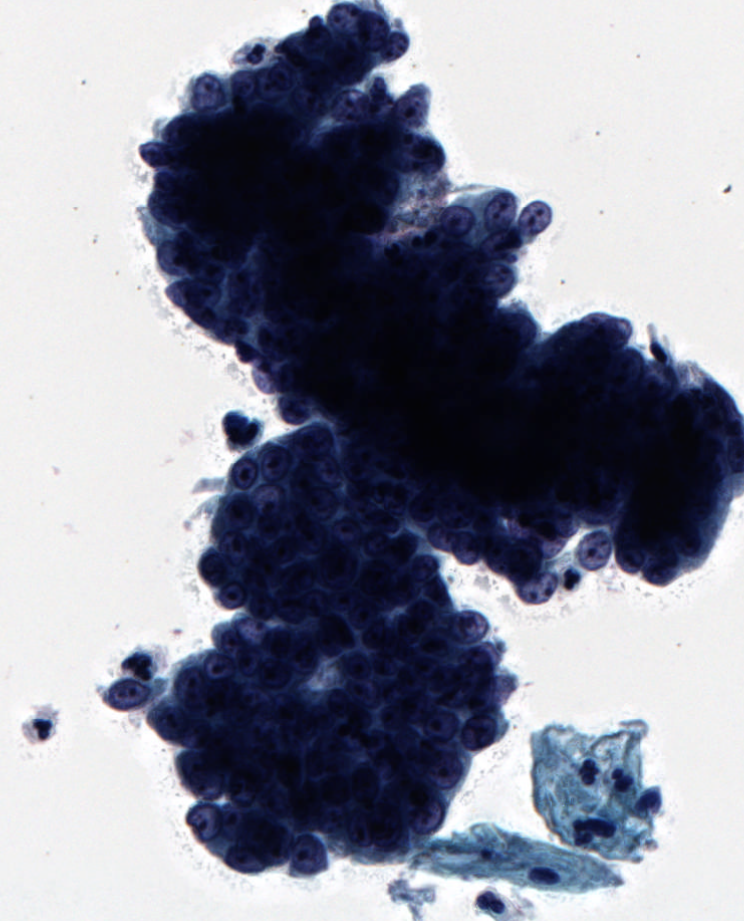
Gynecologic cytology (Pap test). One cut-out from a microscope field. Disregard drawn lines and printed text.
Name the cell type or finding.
Interpretation: adenocarcinoma, NOS.